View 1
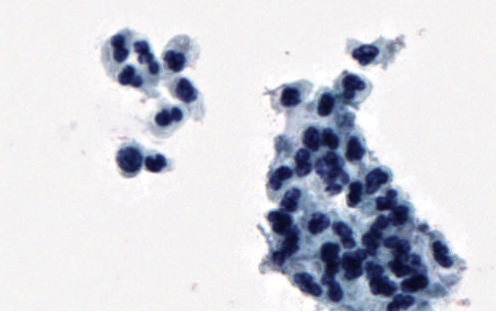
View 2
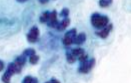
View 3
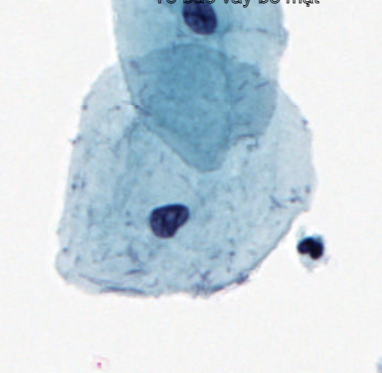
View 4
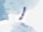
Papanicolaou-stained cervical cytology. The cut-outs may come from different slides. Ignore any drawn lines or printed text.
View 1: polymorphonuclear neutrophil(s)
View 2: polymorphonuclear neutrophil(s)
View 3: intermediate squamous cell(s)
View 4: Candida spp.